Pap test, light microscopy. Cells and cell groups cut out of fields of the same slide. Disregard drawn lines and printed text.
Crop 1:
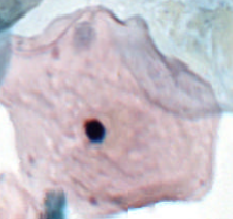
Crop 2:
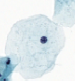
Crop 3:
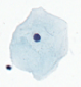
Crop 1: superficial squamous cell(s)
Crop 2: superficial squamous cell(s)
Crop 3: superficial squamous cell(s)